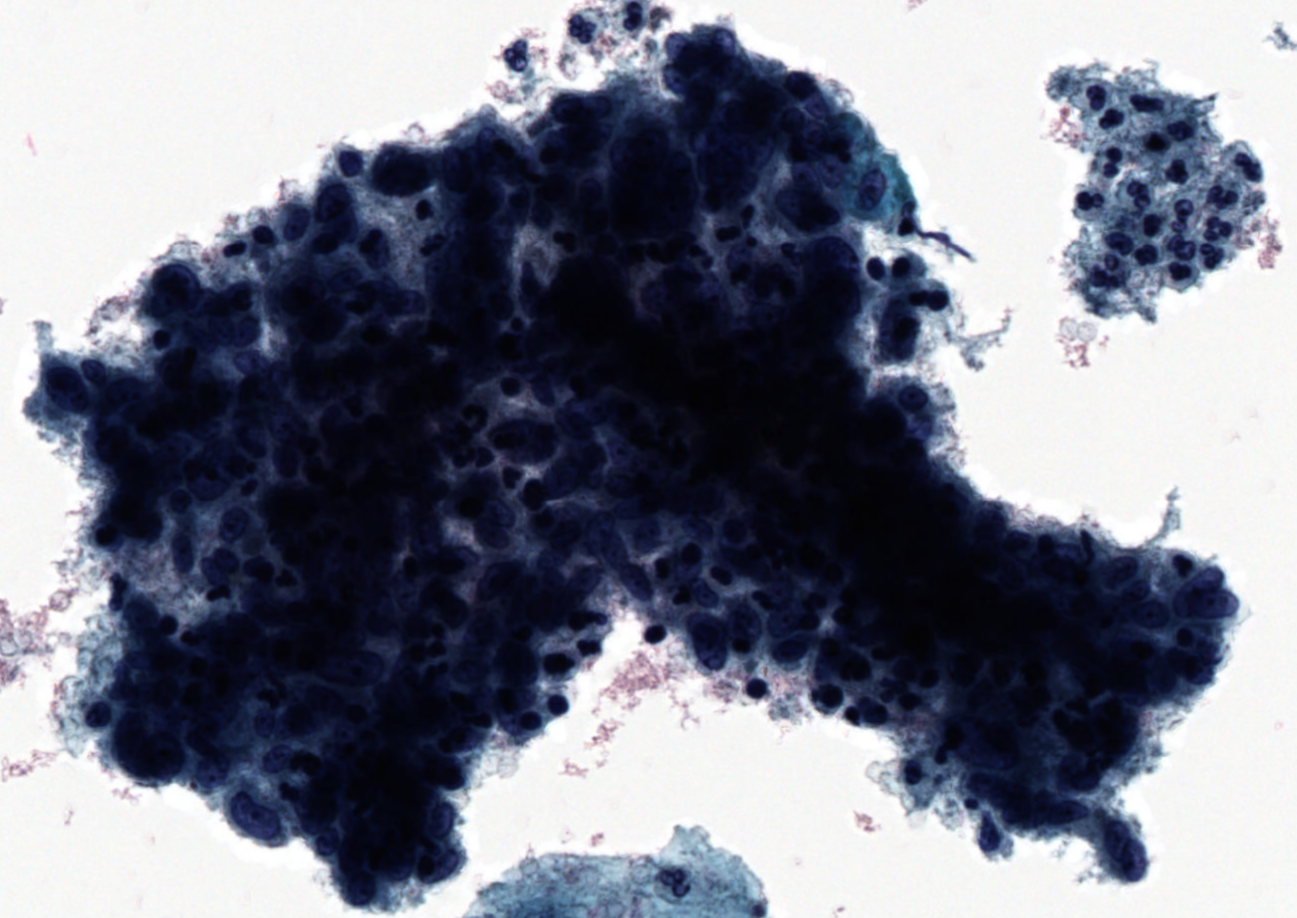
Papanicolaou-stained cervical cytology.
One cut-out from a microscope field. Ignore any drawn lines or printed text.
Interpretation: endometrial adenocarcinoma.